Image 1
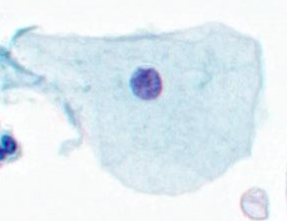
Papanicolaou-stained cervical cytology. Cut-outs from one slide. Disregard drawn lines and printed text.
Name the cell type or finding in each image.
The finding here is intermediate squamous cell(s).
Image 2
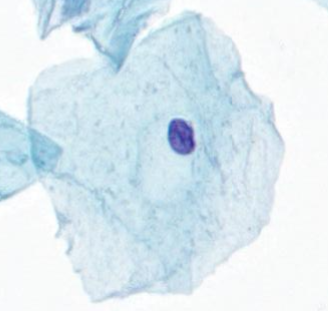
This shows intermediate squamous cell(s).
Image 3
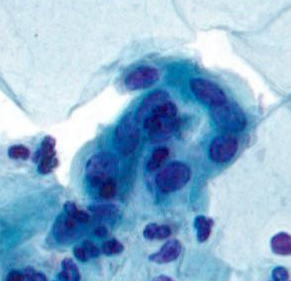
Read as squamous metaplasia.
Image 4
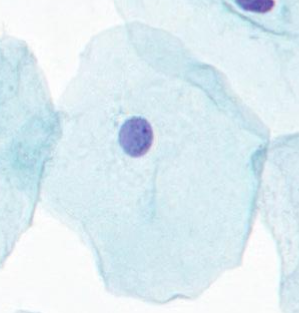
Read as intermediate squamous cell(s).